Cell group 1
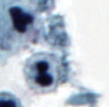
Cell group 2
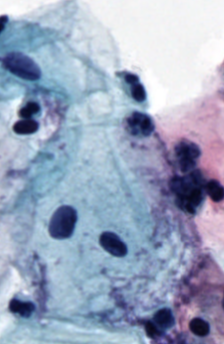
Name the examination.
Cervical cytology, Papanicolaou stain.
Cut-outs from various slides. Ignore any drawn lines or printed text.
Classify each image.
Cell group 1: polymorphonuclear neutrophil(s)
Cell group 2: intermediate squamous cell(s)